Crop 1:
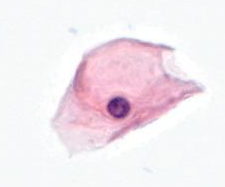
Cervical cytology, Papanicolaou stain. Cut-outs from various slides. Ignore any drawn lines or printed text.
{"finding": "ASC-US", "category": "epithelial cell abnormality, squamous"}
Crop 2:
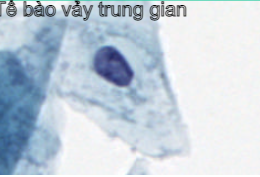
{"finding": "intermediate squamous cell(s)", "category": "normal cellular component"}
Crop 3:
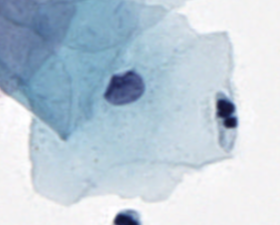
{"finding": "intermediate squamous cell(s)", "category": "normal cellular component"}
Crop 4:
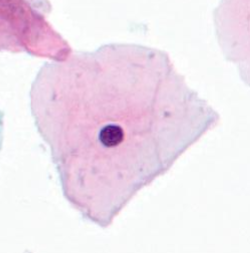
{"finding": "superficial squamous cell(s)", "category": "normal cellular component"}
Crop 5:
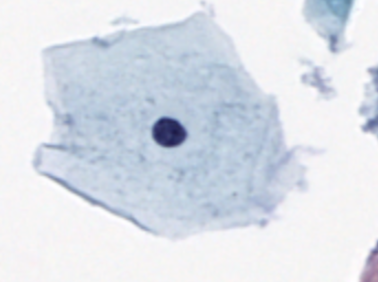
{"finding": "intermediate squamous cell(s)", "category": "normal cellular component"}
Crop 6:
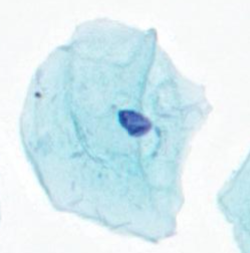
{"finding": "intermediate squamous cell(s)", "category": "normal cellular component"}